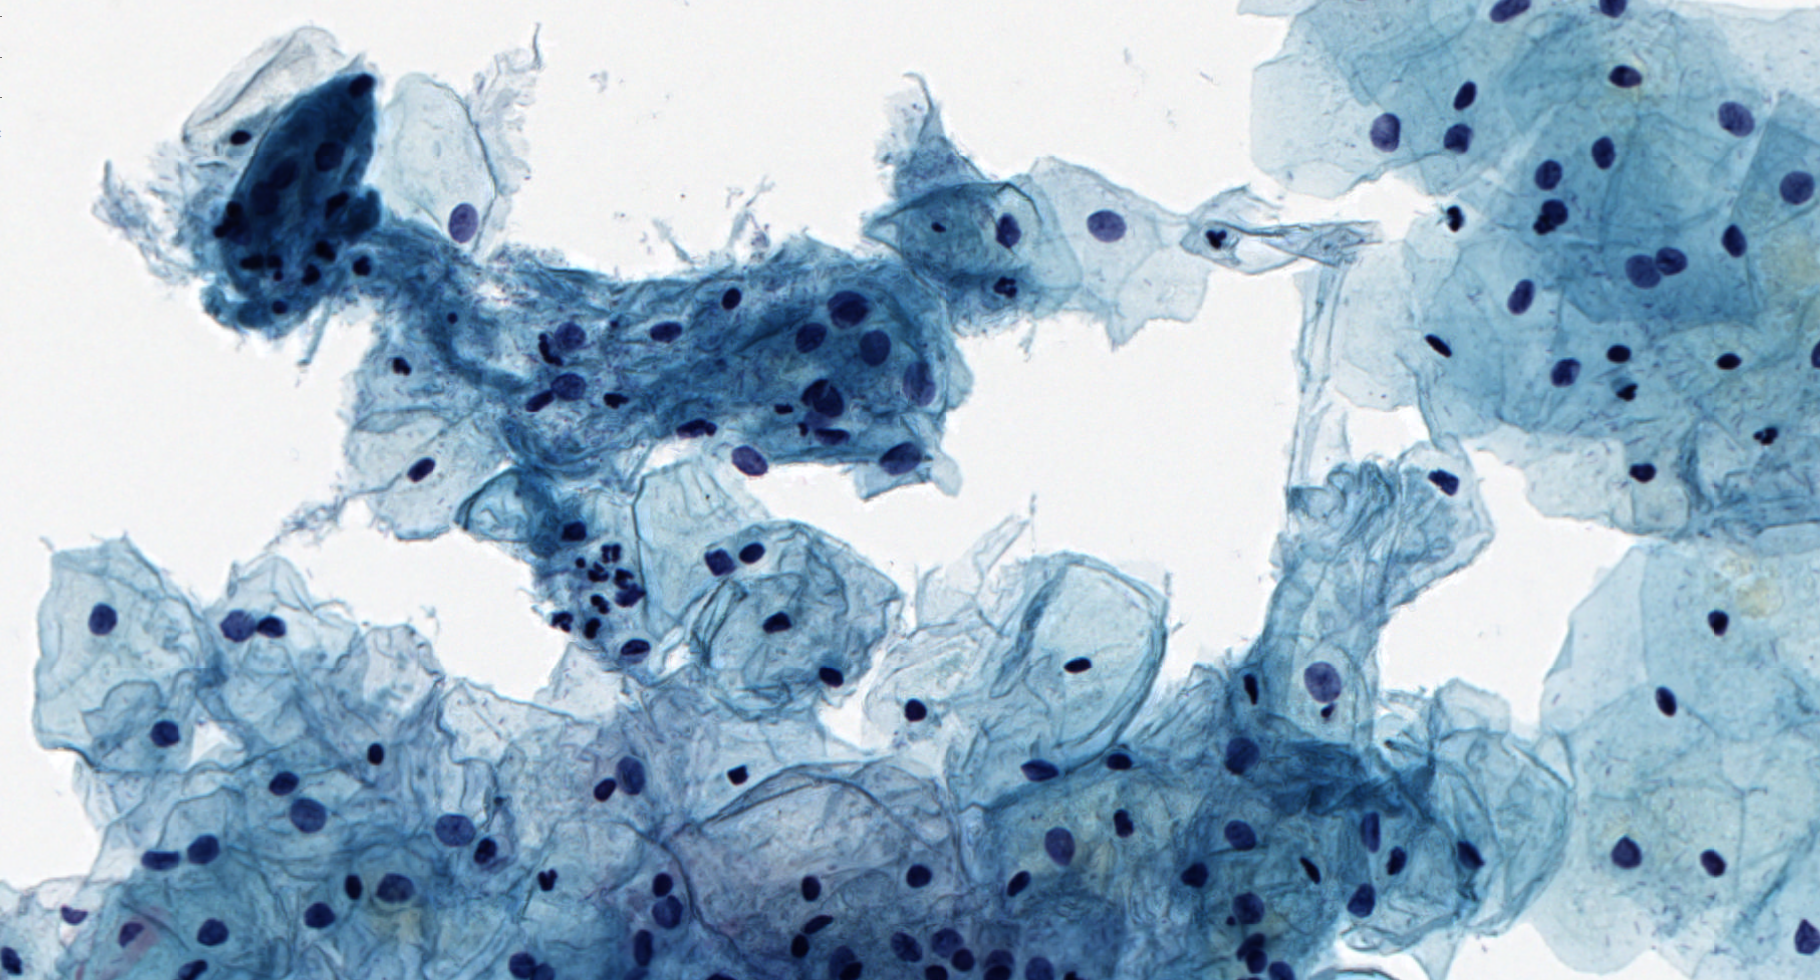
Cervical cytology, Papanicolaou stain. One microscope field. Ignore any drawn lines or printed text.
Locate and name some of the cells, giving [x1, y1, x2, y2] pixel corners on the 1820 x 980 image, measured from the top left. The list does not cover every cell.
- [604, 234, 1034, 497]: atypical squamous cells of undetermined significance (ASC-US)
- [982, 113, 1244, 381]: intermediate squamous cell(s)